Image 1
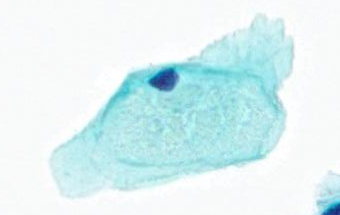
Cervical Pap test under the microscope.
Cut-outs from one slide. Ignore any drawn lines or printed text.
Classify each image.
Superficial squamous cell(s). Category: normal cellular component.
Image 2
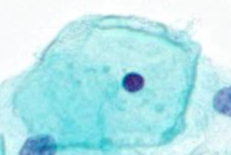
Superficial squamous cell(s). Category: normal cellular component.
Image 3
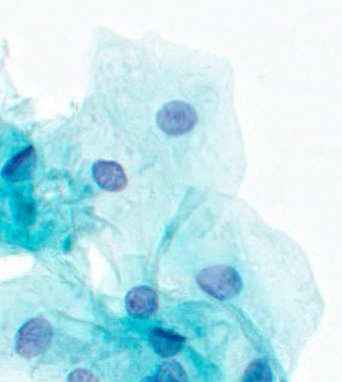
This shows intermediate squamous cell(s).
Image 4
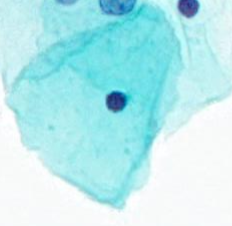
This shows superficial squamous cell(s).